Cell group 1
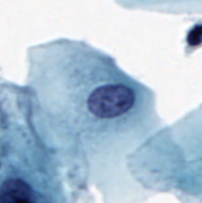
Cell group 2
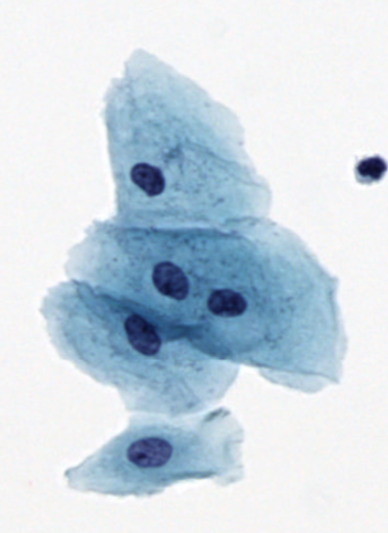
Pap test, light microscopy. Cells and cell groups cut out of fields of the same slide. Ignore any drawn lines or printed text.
Cell group 1: intermediate squamous cell(s)
Cell group 2: intermediate squamous cell(s)